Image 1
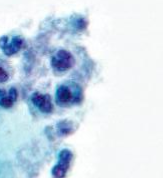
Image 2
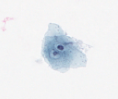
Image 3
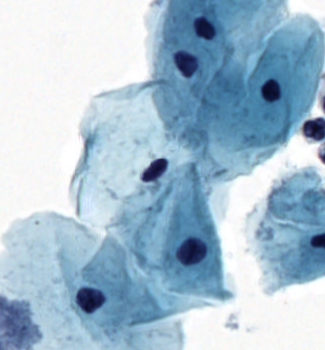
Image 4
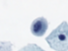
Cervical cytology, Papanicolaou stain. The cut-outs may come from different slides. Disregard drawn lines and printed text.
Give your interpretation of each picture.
Image 1: polymorphonuclear neutrophil(s)
Image 2: squamous cell(s) with a perinuclear halo
Image 3: intermediate squamous cell(s)
Image 4: parabasal cell(s)